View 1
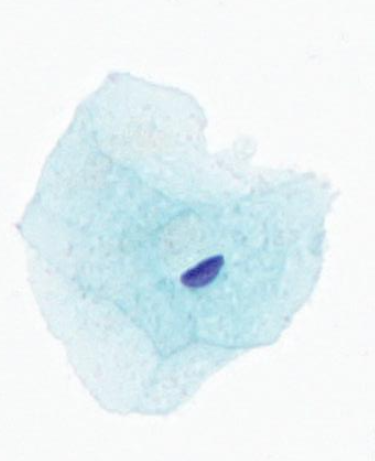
Gynecologic cytology (Pap test).
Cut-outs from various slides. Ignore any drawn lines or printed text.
Finding: superficial squamous cell(s)
Category: normal cellular component
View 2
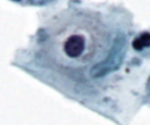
Finding: squamous cell(s) with a perinuclear halo
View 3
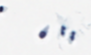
Finding: endocervical cell(s)
Category: normal cellular component
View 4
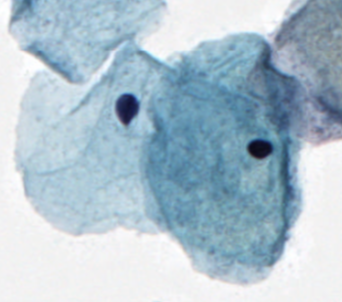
Finding: superficial squamous cell(s)
Category: normal cellular component